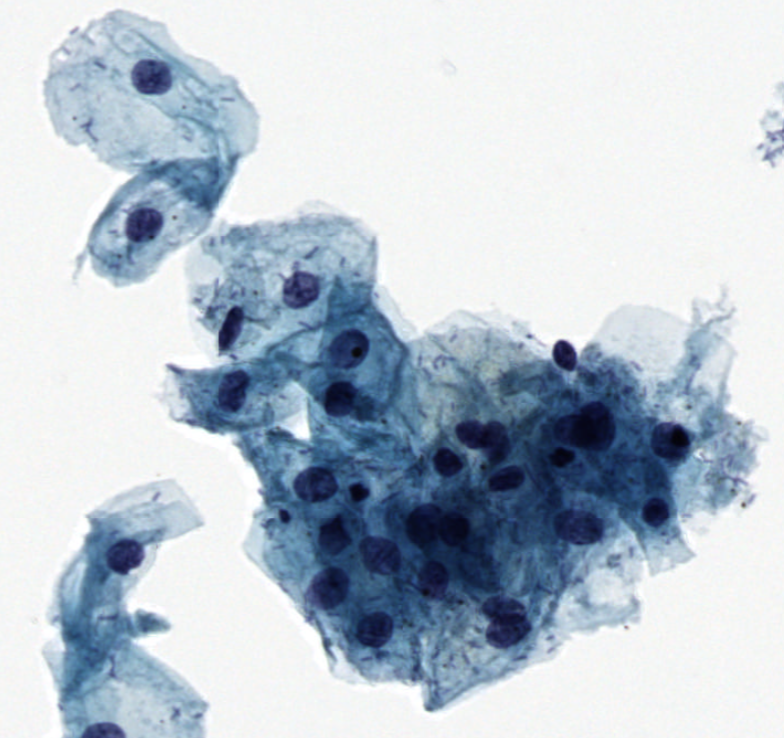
Gynecologic cytology (Pap test).
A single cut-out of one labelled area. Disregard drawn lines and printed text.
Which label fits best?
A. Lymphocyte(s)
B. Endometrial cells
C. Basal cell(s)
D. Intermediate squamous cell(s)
D. Intermediate squamous cell(s)